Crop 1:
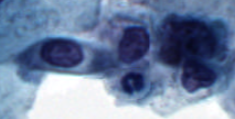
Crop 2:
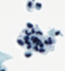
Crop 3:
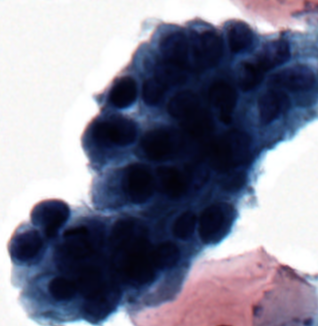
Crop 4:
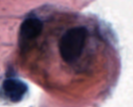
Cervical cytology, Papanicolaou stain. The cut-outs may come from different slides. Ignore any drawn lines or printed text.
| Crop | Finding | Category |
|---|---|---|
| 1 | high-grade squamous intraepithelial lesion (HSIL) | epithelial cell abnormality, squamous |
| 2 | polymorphonuclear neutrophil(s) | - |
| 3 | atypical squamous cells, cannot exclude HSIL (ASC-H) | epithelial cell abnormality, squamous |
| 4 | ASC-US | epithelial cell abnormality, squamous |